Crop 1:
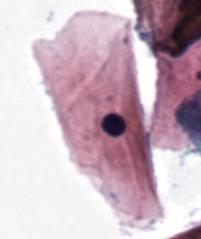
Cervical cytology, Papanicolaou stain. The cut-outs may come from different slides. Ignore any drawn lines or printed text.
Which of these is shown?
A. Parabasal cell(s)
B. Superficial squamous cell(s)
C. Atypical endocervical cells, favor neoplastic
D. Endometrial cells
B. Superficial squamous cell(s)
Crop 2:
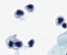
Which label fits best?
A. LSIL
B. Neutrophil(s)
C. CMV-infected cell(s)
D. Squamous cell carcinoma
B. Neutrophil(s)
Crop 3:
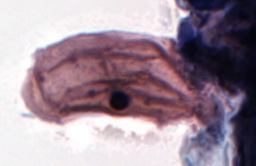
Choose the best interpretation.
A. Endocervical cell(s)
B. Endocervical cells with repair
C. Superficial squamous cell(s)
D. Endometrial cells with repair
C. Superficial squamous cell(s)